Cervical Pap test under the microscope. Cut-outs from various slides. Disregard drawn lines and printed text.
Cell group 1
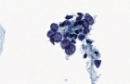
HSIL. Category: epithelial cell abnormality, squamous.
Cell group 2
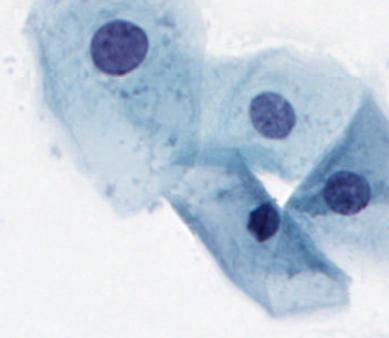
Read as intermediate squamous cell(s).
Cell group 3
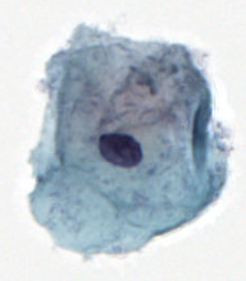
Seen here: intermediate squamous cell(s) (category: normal cellular component).
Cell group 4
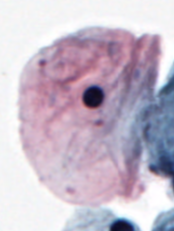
Superficial squamous cell(s).
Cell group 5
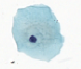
This shows intermediate squamous cell(s).